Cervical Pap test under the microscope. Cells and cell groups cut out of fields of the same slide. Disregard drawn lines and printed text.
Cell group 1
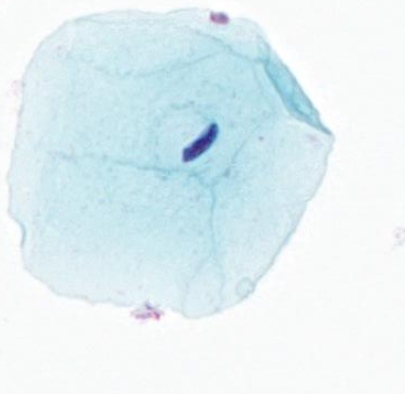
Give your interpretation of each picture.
Superficial squamous cell(s).
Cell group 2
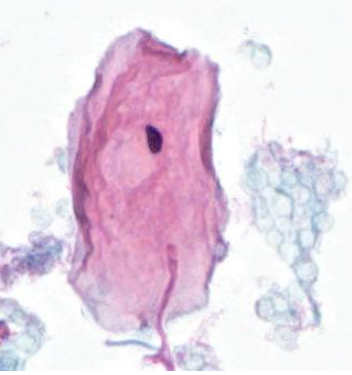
Seen here: superficial squamous cell(s) (category: normal cellular component).
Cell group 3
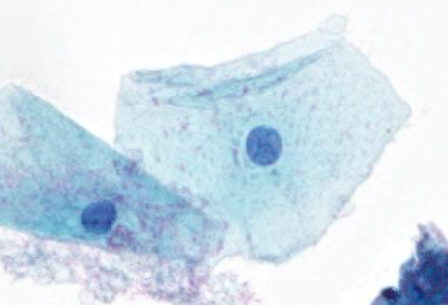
This shows intermediate squamous cell(s).
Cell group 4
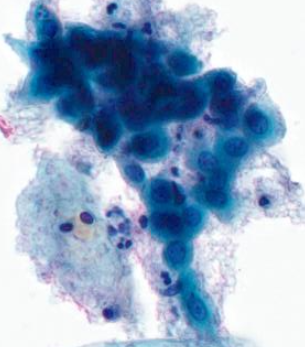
Squamous metaplasia. Category: non-neoplastic finding.
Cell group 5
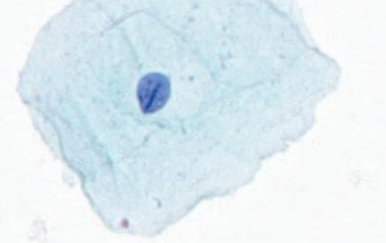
Interpretation: intermediate squamous cell(s).
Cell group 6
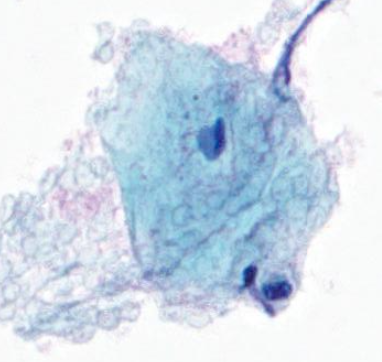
The finding here is intermediate squamous cell(s).
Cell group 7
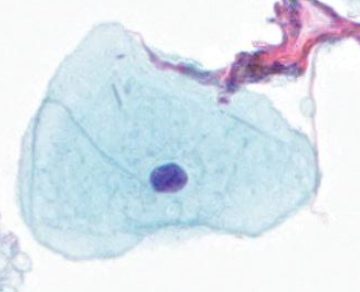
The finding here is intermediate squamous cell(s).
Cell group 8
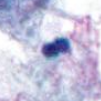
Interpretation: neutrophil(s).